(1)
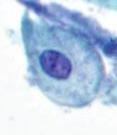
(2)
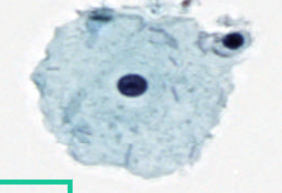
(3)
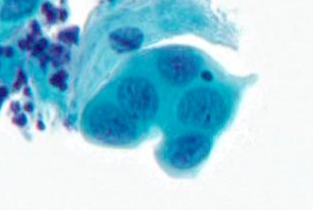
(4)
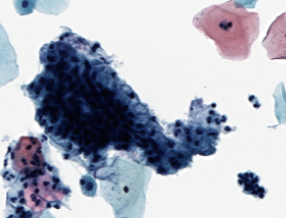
Cervical cytology, Papanicolaou stain.
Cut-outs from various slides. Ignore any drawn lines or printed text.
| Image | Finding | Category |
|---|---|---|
| 1 | squamous metaplasia | non-neoplastic finding |
| 2 | intermediate squamous cell(s) | normal cellular component |
| 3 | squamous metaplasia | non-neoplastic finding |
| 4 | endometrial cells | - |